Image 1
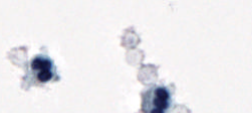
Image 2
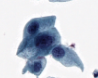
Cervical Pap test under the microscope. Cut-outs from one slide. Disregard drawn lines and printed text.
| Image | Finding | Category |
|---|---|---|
| 1 | neutrophil(s) | - |
| 2 | squamous metaplasia | non-neoplastic finding |